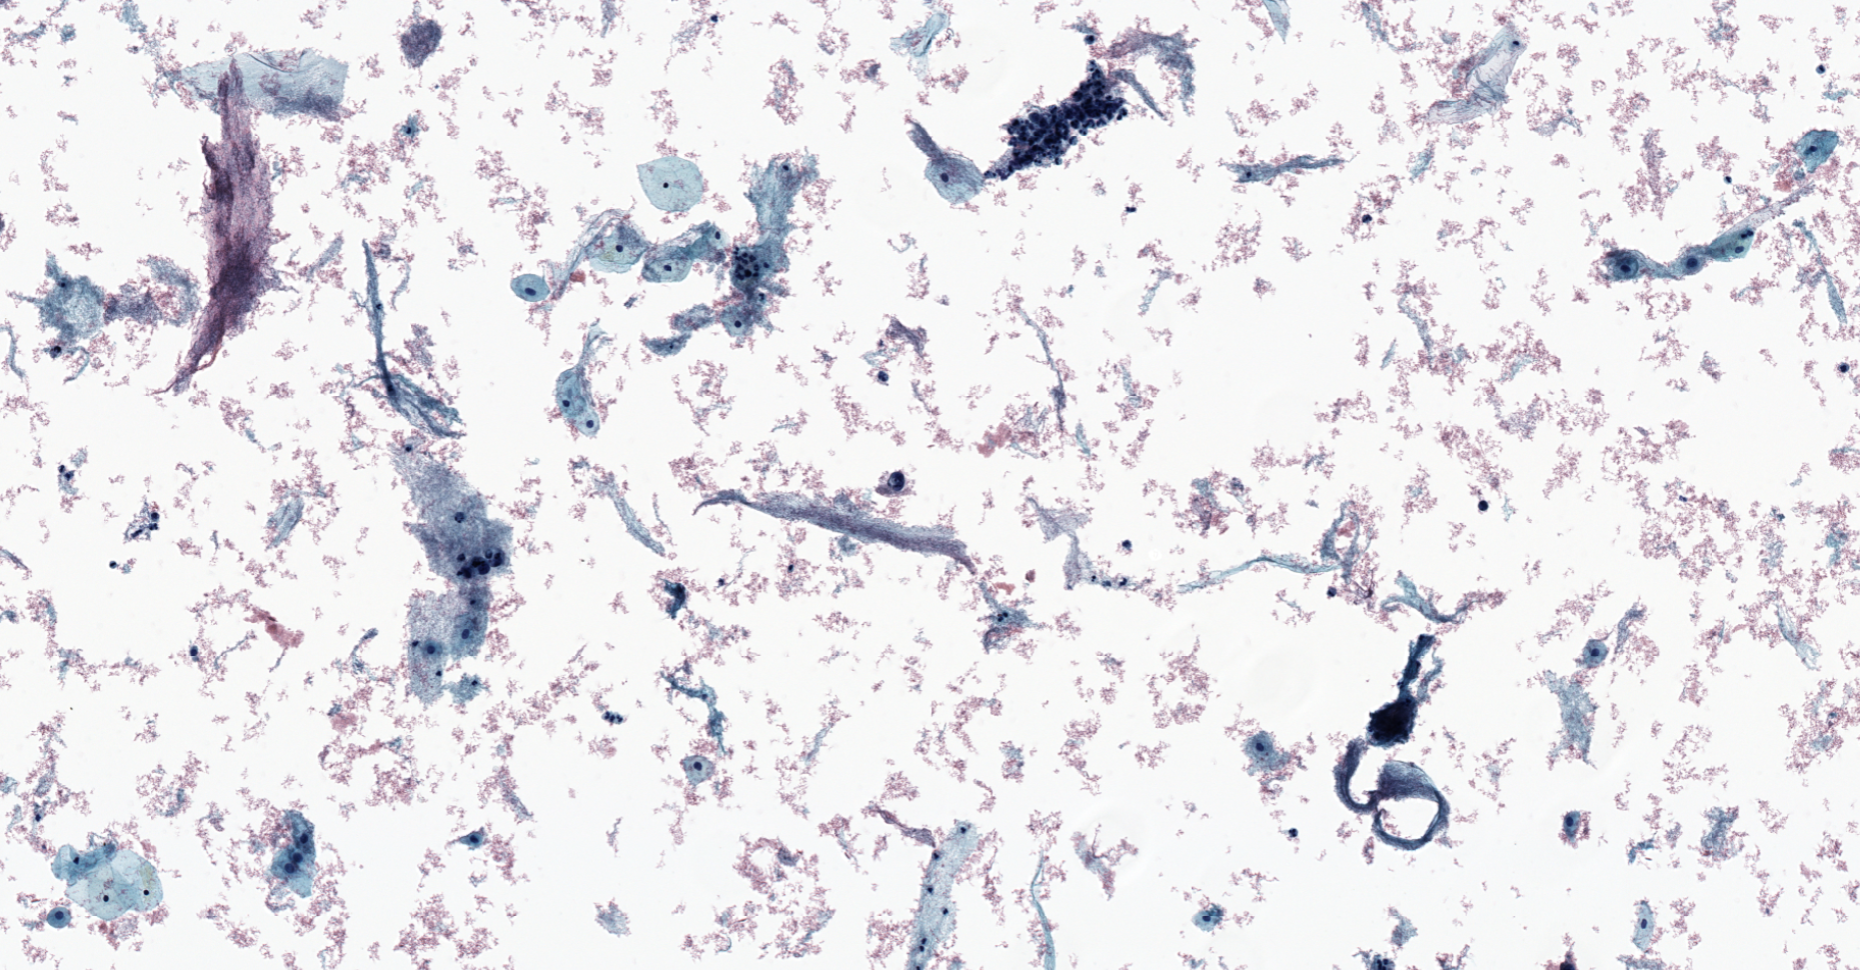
Cervical Pap test under the microscope.
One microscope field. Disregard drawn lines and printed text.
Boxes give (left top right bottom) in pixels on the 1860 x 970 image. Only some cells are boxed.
Basal cell(s) at (35 891 89 942)
Squamous metaplasia at (447 816 517 871)
Squamous metaplasia at (1583 234 1718 317)